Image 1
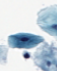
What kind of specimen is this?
Cervical cytology, Papanicolaou stain.
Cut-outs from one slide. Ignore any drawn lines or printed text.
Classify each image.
Seen here: superficial squamous cell(s) (category: normal cellular component).
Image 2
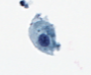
Squamous metaplasia.
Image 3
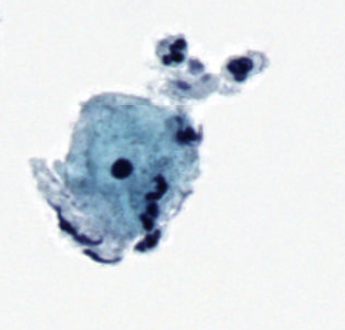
Interpretation: superficial squamous cell(s).
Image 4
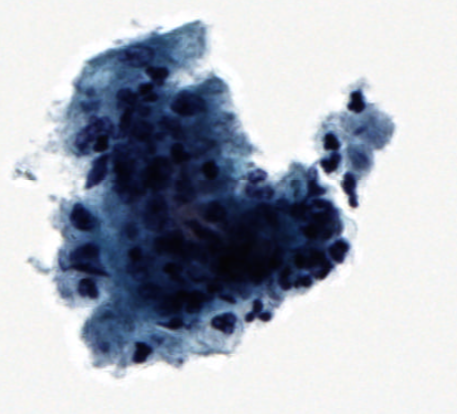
Neutrophil(s).
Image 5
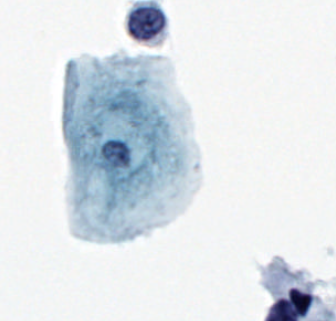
Seen here: intermediate squamous cell(s) (category: normal cellular component).
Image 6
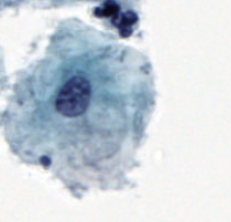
Read as shift in flora suggestive of bacterial vaginosis.